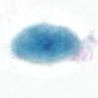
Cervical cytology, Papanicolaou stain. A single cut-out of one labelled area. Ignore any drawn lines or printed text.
{"finding": "Trichomonas vaginalis", "category": "organism"}